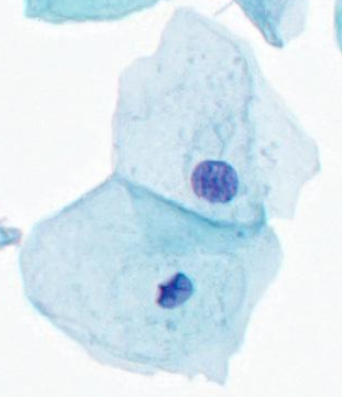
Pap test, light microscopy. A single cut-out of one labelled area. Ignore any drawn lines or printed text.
The finding here is intermediate squamous cell(s).